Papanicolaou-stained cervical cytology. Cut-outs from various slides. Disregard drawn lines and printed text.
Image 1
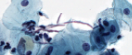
Finding: fungal organisms morphologically consistent with Candida spp.
Category: organism
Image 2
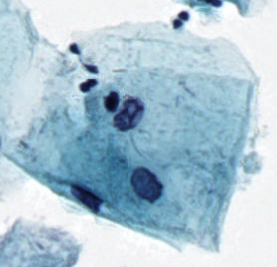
Finding: intermediate squamous cell(s)
Category: normal cellular component
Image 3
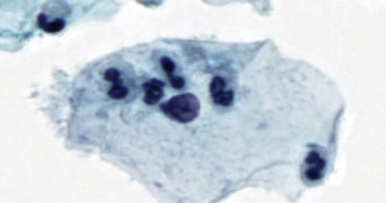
Finding: intermediate squamous cell(s)
Category: normal cellular component
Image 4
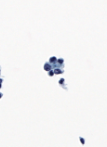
Finding: neutrophil(s)
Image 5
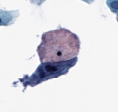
Finding: Gardnerella vaginalis (shift in flora suggestive of bacterial vaginosis)
Category: organism